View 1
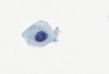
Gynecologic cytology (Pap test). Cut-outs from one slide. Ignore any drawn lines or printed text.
This shows squamous metaplasia.
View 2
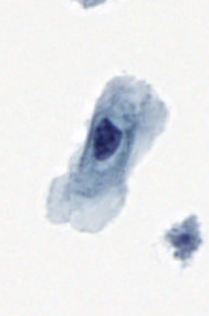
Seen here: intermediate squamous cell(s) (category: normal cellular component).
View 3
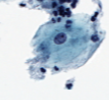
Seen here: intermediate squamous cell(s) (category: normal cellular component).
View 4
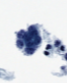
Endocervical cells with repair.
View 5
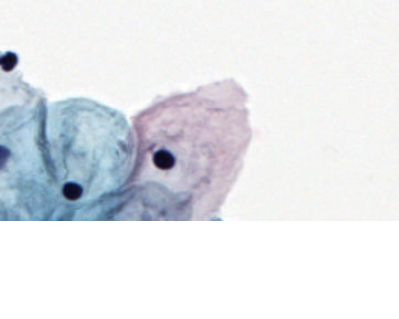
The finding here is superficial squamous cell(s).